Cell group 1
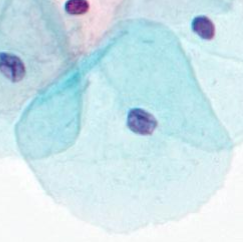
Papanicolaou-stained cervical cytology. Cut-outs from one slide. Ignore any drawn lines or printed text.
Finding: intermediate squamous cell(s)
Category: normal cellular component
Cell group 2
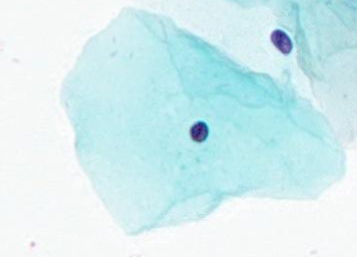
Finding: superficial squamous cell(s)
Category: normal cellular component
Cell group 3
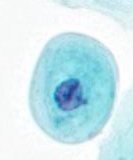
Finding: parabasal cell(s)
Category: normal cellular component
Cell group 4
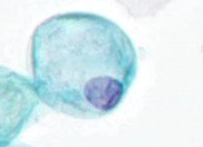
Finding: parabasal cell(s)
Category: normal cellular component